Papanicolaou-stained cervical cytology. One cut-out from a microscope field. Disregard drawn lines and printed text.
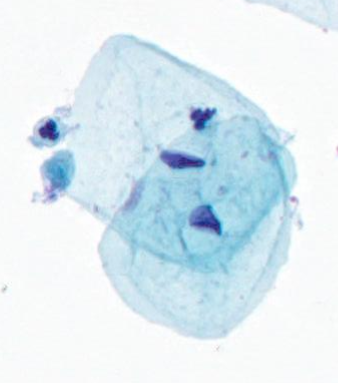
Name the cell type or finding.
Intermediate squamous cell(s). Category: normal cellular component.